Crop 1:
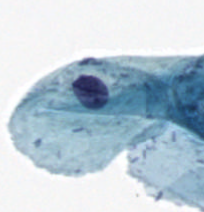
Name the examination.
Cervical Pap test under the microscope.
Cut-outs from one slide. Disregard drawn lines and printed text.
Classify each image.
Intermediate squamous cell(s).
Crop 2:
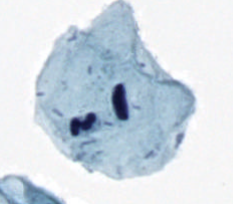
Seen here: superficial squamous cell(s) (category: normal cellular component).
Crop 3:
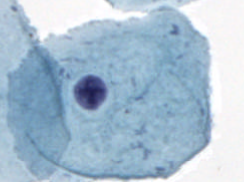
The finding here is intermediate squamous cell(s).
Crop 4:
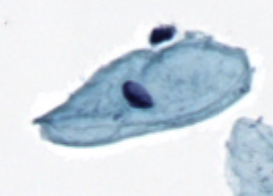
Interpretation: intermediate squamous cell(s).
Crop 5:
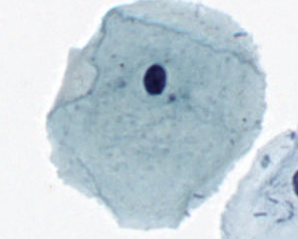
Read as superficial squamous cell(s).